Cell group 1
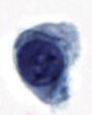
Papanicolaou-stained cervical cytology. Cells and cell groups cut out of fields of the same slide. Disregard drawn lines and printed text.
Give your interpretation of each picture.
This shows atypical squamous cells, cannot exclude HSIL (ASC-H).
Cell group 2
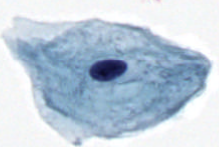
This shows intermediate squamous cell(s).
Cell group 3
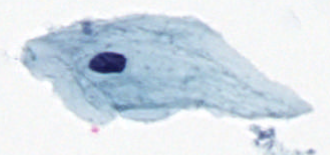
Intermediate squamous cell(s). Category: normal cellular component.
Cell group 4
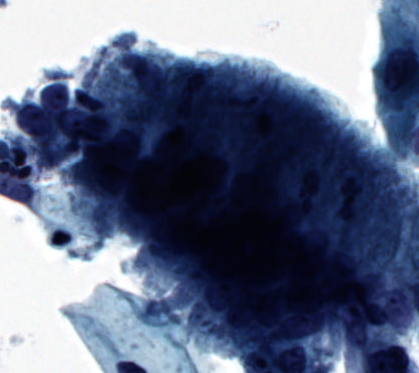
Endocervical glandular cell(s). Category: normal cellular component.
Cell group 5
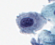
This shows atypical squamous cells, cannot exclude HSIL (ASC-H).
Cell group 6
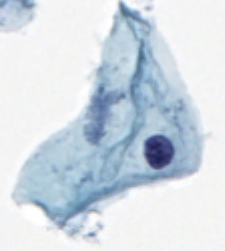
This shows intermediate squamous cell(s).
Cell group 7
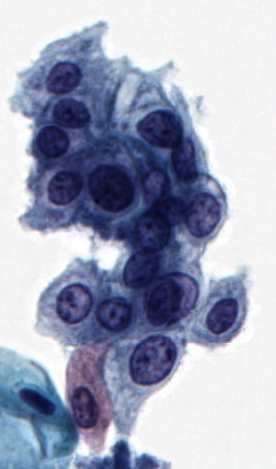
This shows HSIL.
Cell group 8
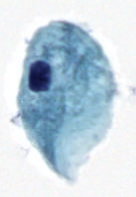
Intermediate squamous cell(s). Category: normal cellular component.